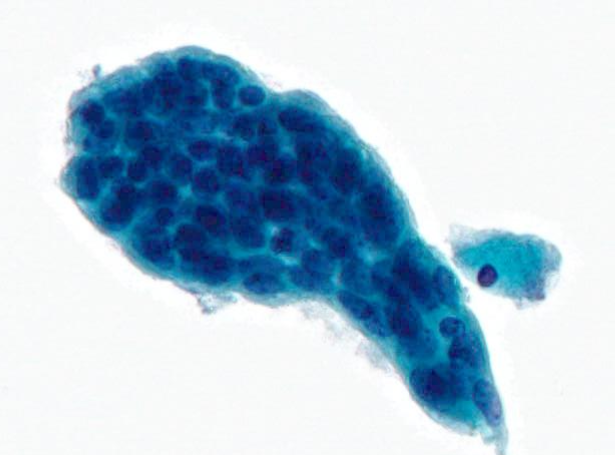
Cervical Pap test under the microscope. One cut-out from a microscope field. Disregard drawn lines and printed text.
Finding: endocervical cell(s)
Category: normal cellular component